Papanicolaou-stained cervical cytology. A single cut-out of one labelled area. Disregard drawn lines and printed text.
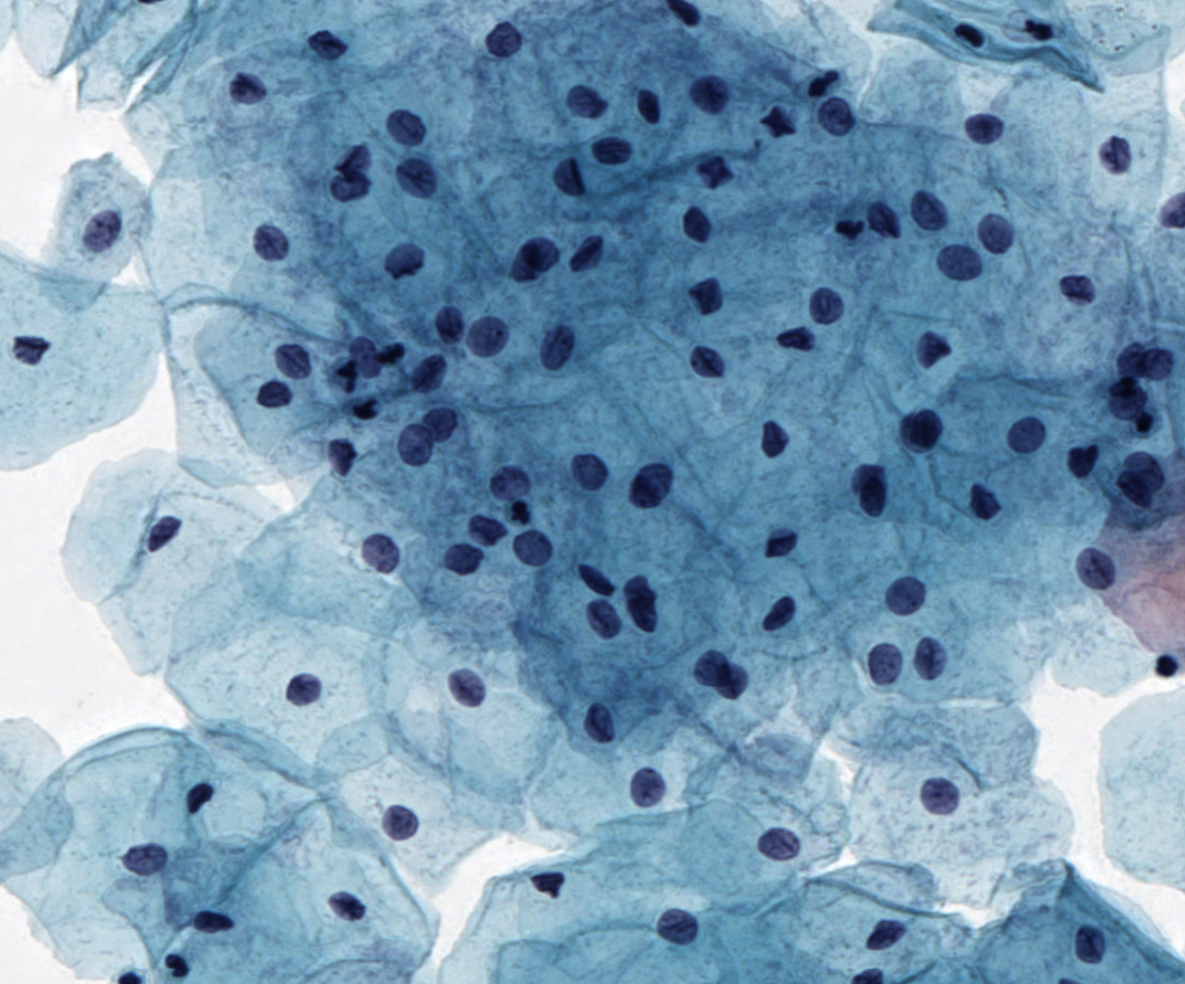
Interpretation: intermediate squamous cell(s).